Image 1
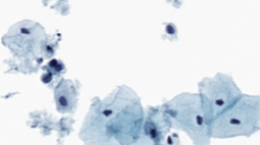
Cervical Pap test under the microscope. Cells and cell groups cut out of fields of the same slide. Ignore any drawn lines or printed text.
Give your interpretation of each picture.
Seen here: superficial squamous cell(s) (category: normal cellular component).
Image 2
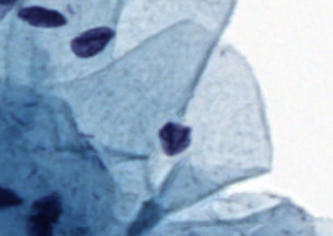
Intermediate squamous cell(s). Category: normal cellular component.
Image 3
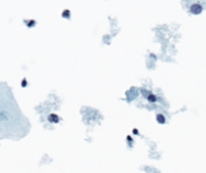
This shows neutrophil(s).
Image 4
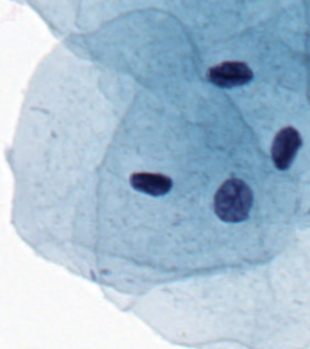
Read as intermediate squamous cell(s).